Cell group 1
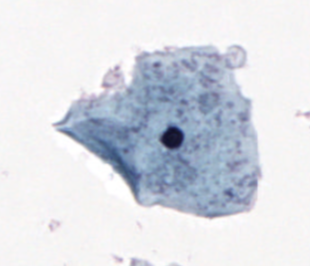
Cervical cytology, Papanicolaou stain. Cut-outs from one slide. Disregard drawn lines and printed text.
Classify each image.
Interpretation: superficial squamous cell(s).
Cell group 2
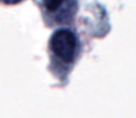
Read as histiocyte(s).
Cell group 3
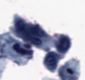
Squamous metaplasia.